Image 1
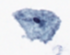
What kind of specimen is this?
Gynecologic cytology (Pap test).
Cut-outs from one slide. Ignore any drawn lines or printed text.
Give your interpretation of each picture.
Interpretation: shift in flora suggestive of bacterial vaginosis.
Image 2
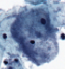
Seen here: shift in flora suggestive of bacterial vaginosis (category: organism).